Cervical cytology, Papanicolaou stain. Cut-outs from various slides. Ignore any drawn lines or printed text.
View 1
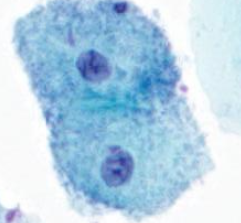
Finding: Gardnerella vaginalis (shift in flora suggestive of bacterial vaginosis)
Category: organism
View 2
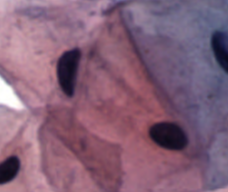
Finding: superficial squamous cell(s)
Category: normal cellular component
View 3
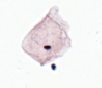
Finding: superficial squamous cell(s)
Category: normal cellular component
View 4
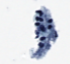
Finding: polymorphonuclear neutrophil(s)
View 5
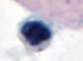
Finding: polymorphonuclear neutrophil(s)
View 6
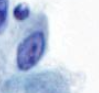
Finding: histiocyte(s)